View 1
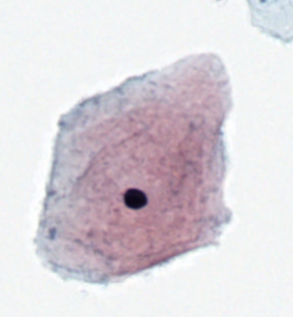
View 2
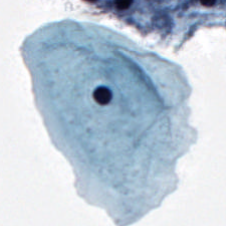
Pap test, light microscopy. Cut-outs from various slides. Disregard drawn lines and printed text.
{"view_1": "superficial squamous cell(s)", "view_2": "superficial squamous cell(s)"}